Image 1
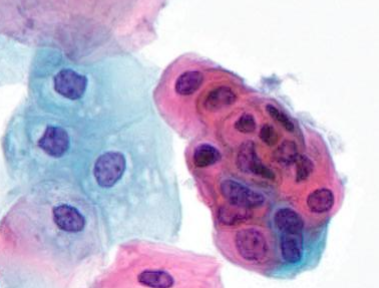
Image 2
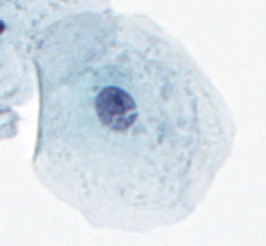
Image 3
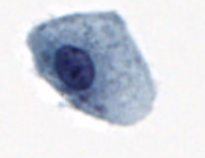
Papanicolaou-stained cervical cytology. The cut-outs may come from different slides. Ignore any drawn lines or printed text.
{"image_1": "LSIL", "image_2": "intermediate squamous cell(s)", "image_3": "ASC-US"}